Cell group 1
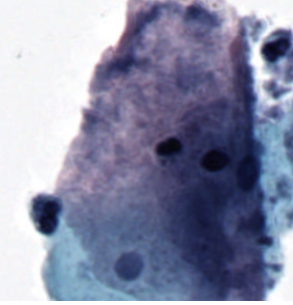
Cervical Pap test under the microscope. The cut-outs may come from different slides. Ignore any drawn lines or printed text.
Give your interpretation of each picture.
Shift in flora suggestive of bacterial vaginosis.
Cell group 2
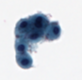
This shows parabasal cell(s).
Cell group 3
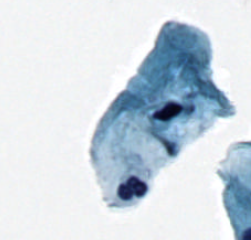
This shows superficial squamous cell(s).
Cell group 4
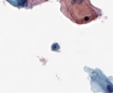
Trichomonas vaginalis.
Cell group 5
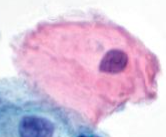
The finding here is keratotic change.
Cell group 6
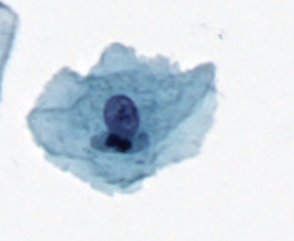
Intermediate squamous cell(s). Category: normal cellular component.